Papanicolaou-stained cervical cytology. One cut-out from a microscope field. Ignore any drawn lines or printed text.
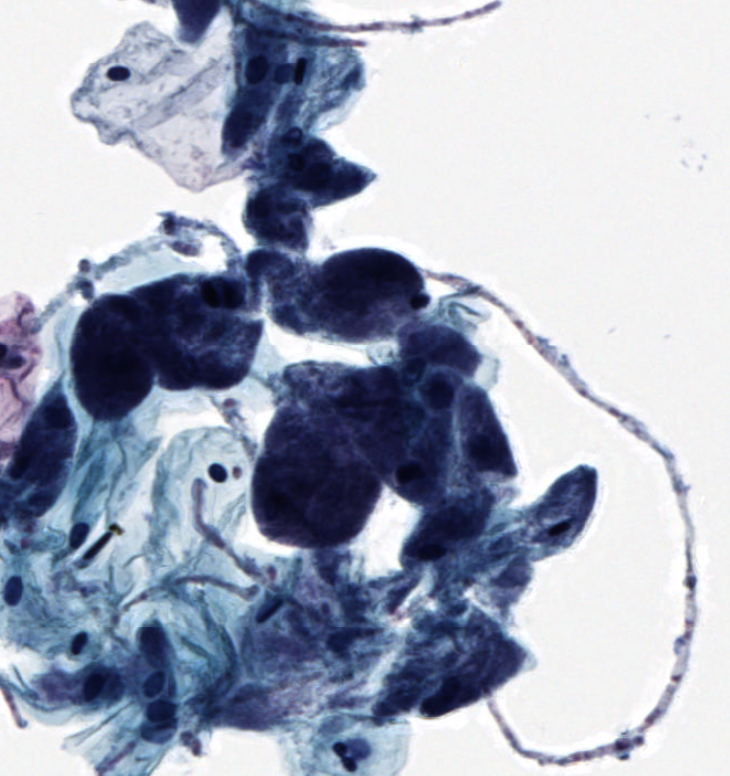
Interpretation: fungal organisms morphologically consistent with Candida spp.